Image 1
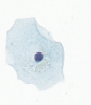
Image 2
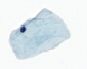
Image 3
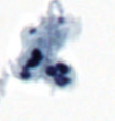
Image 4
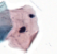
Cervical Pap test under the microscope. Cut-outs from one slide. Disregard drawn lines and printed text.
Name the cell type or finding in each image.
Image 1: superficial squamous cell(s)
Image 2: superficial squamous cell(s)
Image 3: polymorphonuclear neutrophil(s)
Image 4: superficial squamous cell(s)